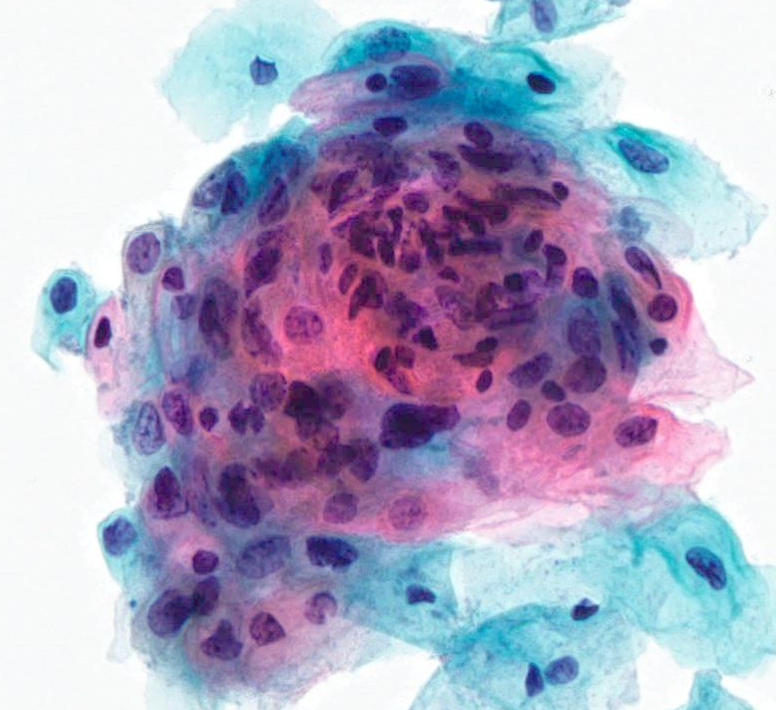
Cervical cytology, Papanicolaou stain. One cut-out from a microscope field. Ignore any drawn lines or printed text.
{"finding": "HSIL", "category": "epithelial cell abnormality, squamous"}